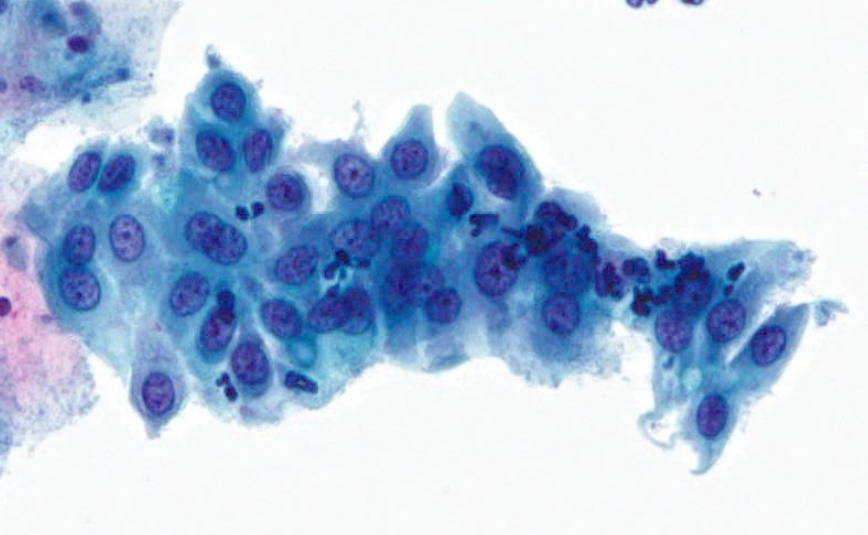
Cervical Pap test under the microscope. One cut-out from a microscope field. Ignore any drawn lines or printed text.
Finding: squamous metaplasia
Category: non-neoplastic finding